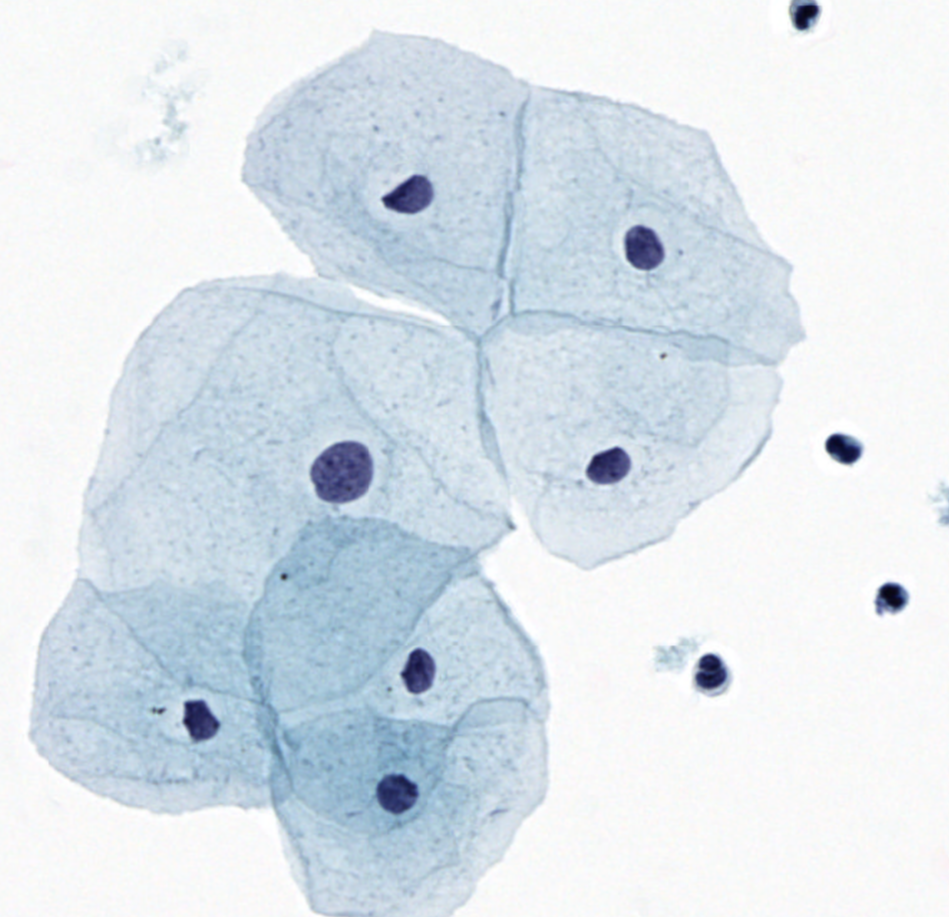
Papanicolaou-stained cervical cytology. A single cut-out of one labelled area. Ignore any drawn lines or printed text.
The finding here is intermediate squamous cell(s).